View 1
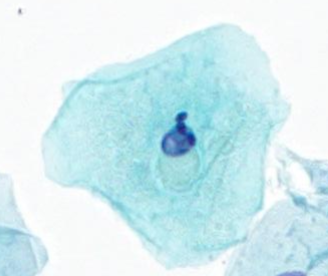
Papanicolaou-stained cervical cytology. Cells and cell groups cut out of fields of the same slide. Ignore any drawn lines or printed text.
{"finding": "intermediate squamous cell(s)", "category": "normal cellular component"}
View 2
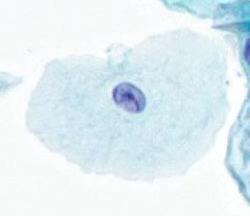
{"finding": "intermediate squamous cell(s)", "category": "normal cellular component"}
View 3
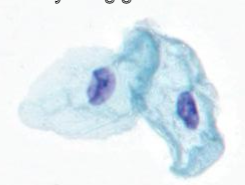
{"finding": "intermediate squamous cell(s)", "category": "normal cellular component"}
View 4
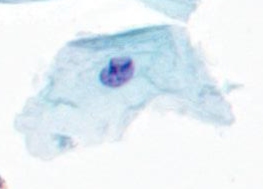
{"finding": "intermediate squamous cell(s)", "category": "normal cellular component"}
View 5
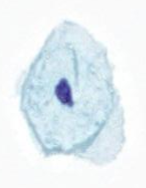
{"finding": "intermediate squamous cell(s)", "category": "normal cellular component"}
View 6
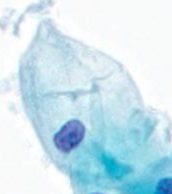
{"finding": "ASC-US", "category": "epithelial cell abnormality, squamous"}
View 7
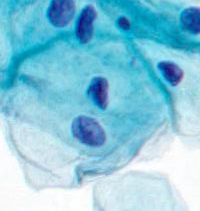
{"finding": "intermediate squamous cell(s)", "category": "normal cellular component"}
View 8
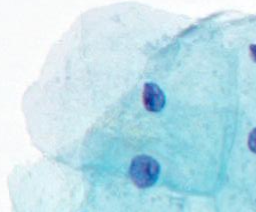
{"finding": "intermediate squamous cell(s)", "category": "normal cellular component"}